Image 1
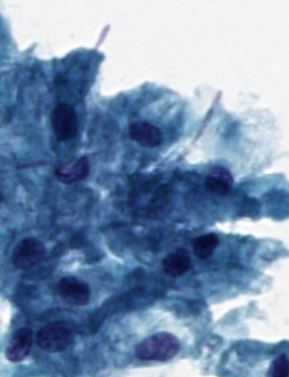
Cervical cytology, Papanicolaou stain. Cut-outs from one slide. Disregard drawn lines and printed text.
Finding: Candida spp.
Category: organism
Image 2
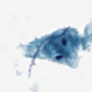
Finding: Candida spp.
Category: organism
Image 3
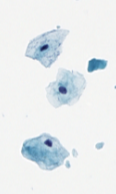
Finding: superficial squamous cell(s)
Category: normal cellular component
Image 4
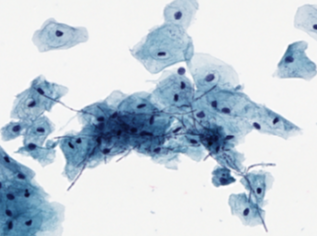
Finding: Candida spp.
Category: organism
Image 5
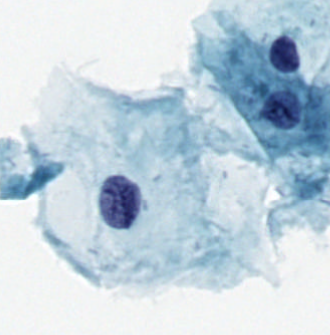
Finding: intermediate squamous cell(s)
Category: normal cellular component